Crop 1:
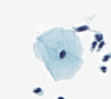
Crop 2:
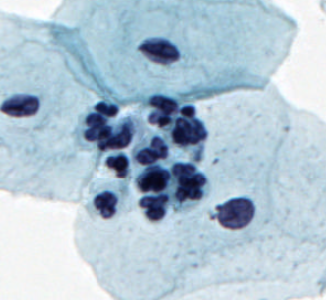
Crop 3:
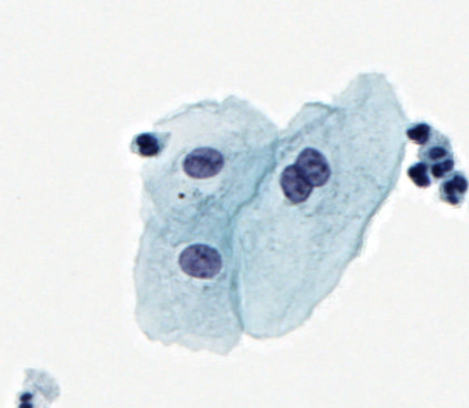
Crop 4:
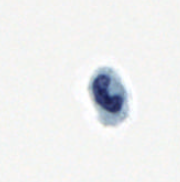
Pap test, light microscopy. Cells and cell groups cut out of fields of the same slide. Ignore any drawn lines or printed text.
Crop 1: intermediate squamous cell(s)
Crop 2: polymorphonuclear neutrophil(s)
Crop 3: intermediate squamous cell(s)
Crop 4: polymorphonuclear neutrophil(s)